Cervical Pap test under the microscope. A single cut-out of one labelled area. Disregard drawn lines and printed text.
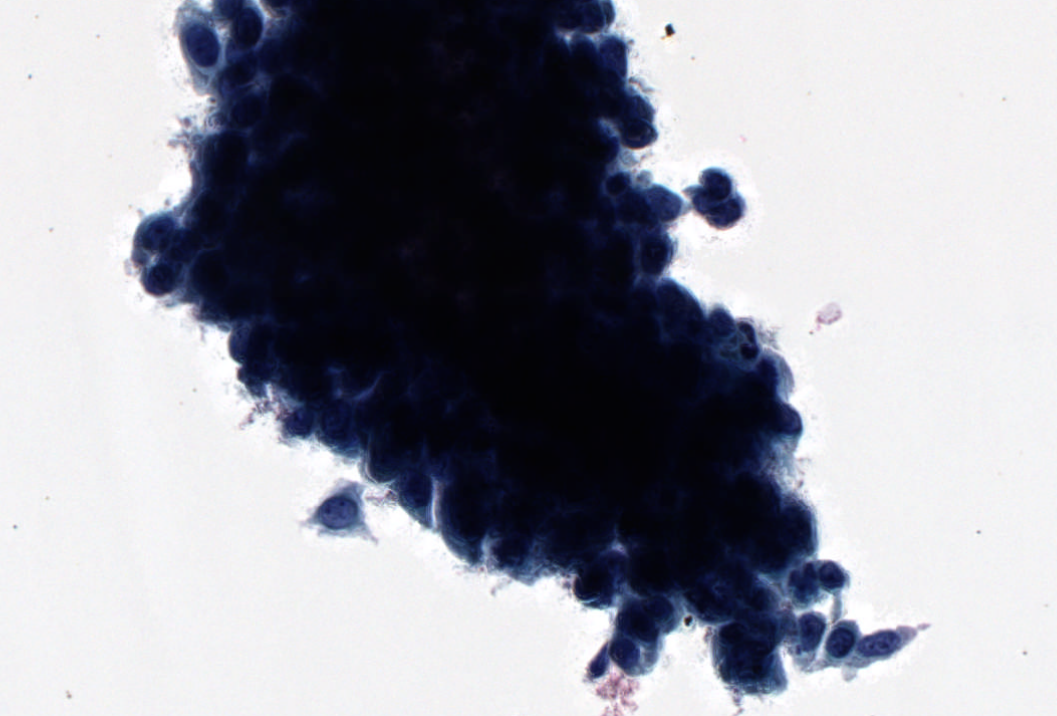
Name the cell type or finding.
ASC-H. Category: epithelial cell abnormality, squamous.